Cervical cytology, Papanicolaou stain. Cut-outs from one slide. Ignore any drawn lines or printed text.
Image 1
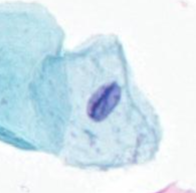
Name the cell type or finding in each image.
The finding here is intermediate squamous cell(s).
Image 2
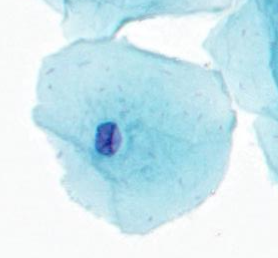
This shows intermediate squamous cell(s).
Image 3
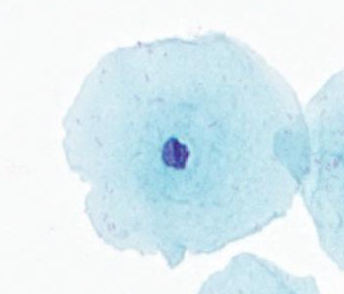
Intermediate squamous cell(s).